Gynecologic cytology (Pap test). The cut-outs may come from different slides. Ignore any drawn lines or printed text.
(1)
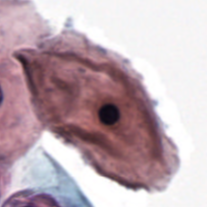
This shows superficial squamous cell(s).
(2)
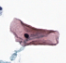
The finding here is superficial squamous cell(s).